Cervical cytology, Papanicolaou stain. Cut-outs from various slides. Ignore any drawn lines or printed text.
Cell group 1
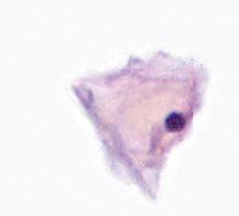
Seen here: superficial squamous cell(s) (category: normal cellular component).
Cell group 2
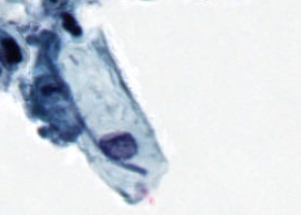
Interpretation: intermediate squamous cell(s).
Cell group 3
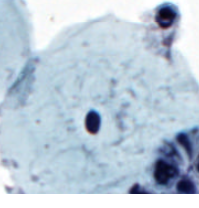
Seen here: superficial squamous cell(s) (category: normal cellular component).
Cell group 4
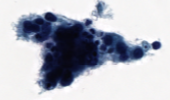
This shows atypical squamous cells, cannot exclude HSIL (ASC-H).